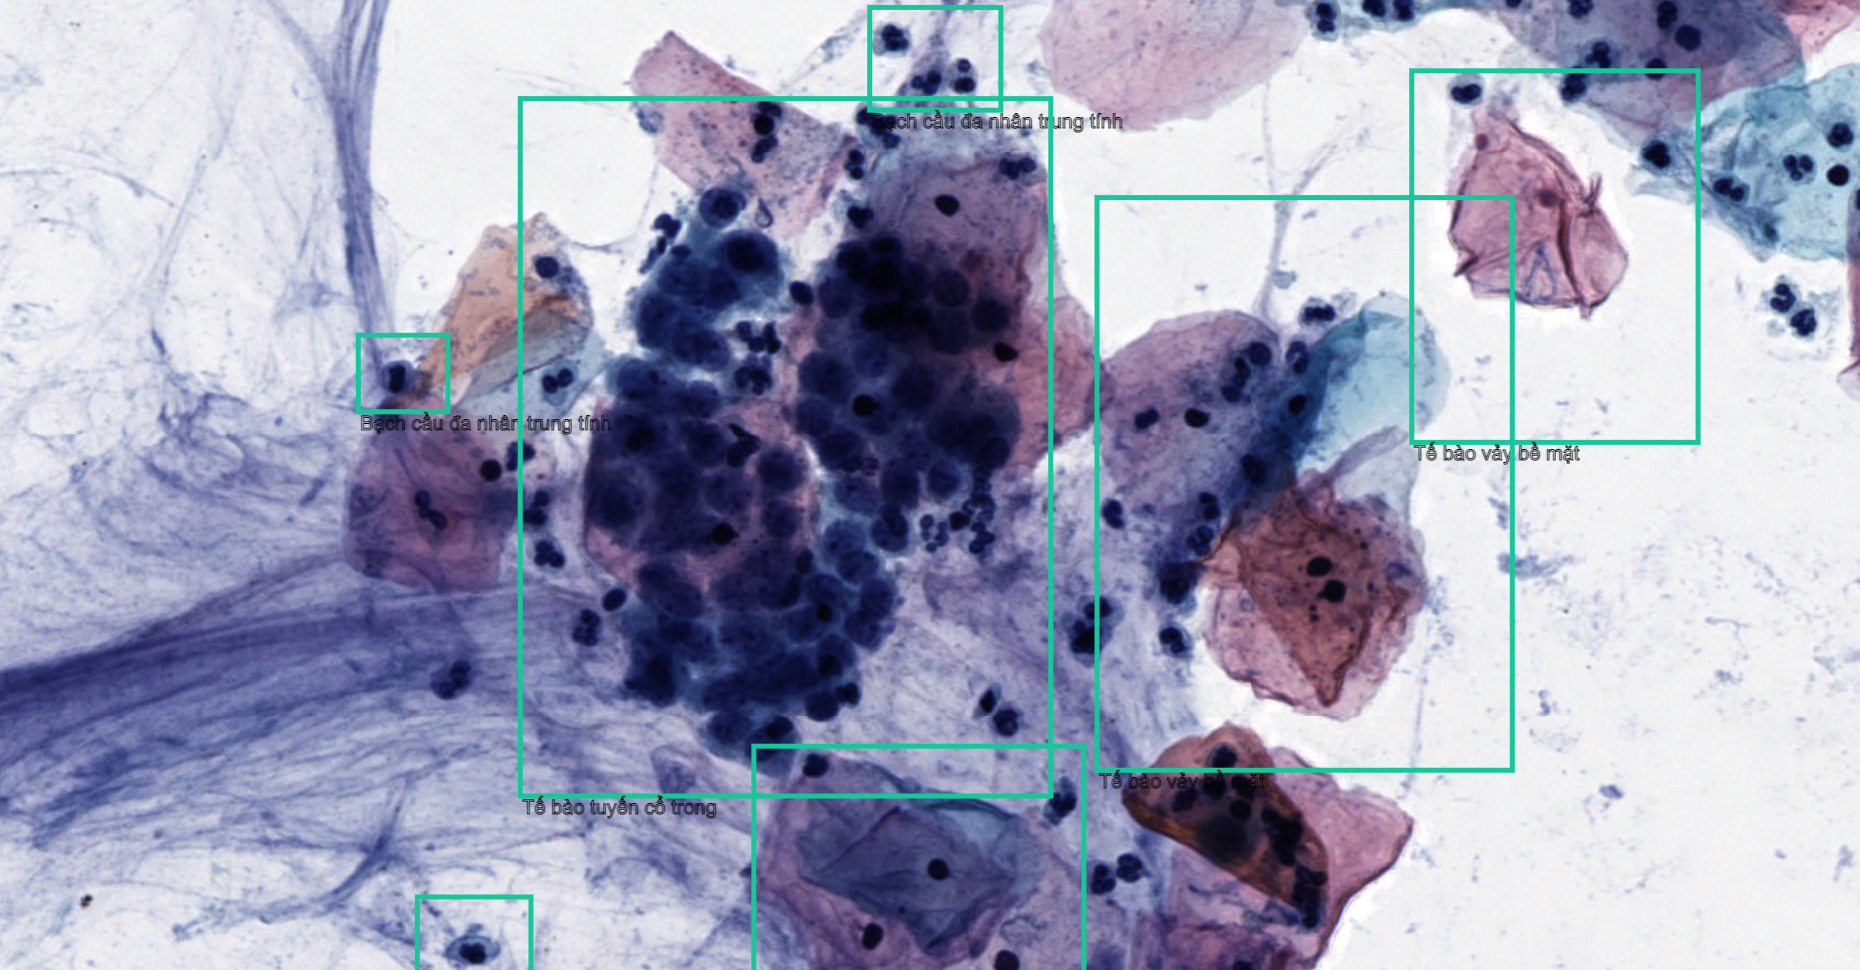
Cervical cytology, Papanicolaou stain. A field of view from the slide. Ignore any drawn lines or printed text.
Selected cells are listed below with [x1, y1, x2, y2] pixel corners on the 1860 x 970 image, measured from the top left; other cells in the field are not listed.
1. Polymorphonuclear neutrophil(s): [358, 335, 448, 412]
2. Endocervical glandular cell(s): [520, 99, 1051, 796]
3. Polymorphonuclear neutrophil(s): [717, 300, 815, 405]
4. Polymorphonuclear neutrophil(s): [870, 7, 1001, 110]
5. Polymorphonuclear neutrophil(s): [1029, 536, 1147, 689]
6. Polymorphonuclear neutrophil(s): [1029, 761, 1108, 851]
7. Superficial squamous cell(s): [1097, 198, 1512, 770]
8. Polymorphonuclear neutrophil(s): [1292, 261, 1375, 355]
9. Polymorphonuclear neutrophil(s): [1438, 47, 1514, 123]
10. Polymorphonuclear neutrophil(s): [1737, 254, 1860, 364]